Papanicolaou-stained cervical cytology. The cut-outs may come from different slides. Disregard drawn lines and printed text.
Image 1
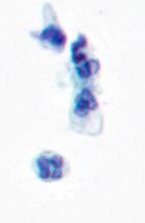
Finding: polymorphonuclear neutrophil(s)
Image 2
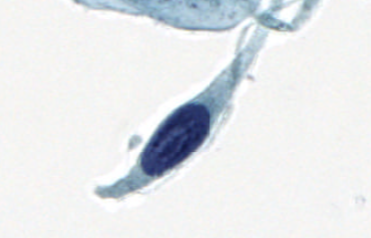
Finding: high-grade squamous intraepithelial lesion (HSIL)
Category: epithelial cell abnormality, squamous
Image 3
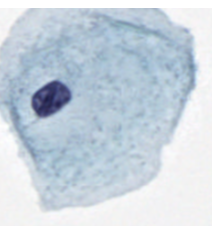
Finding: intermediate squamous cell(s)
Category: normal cellular component
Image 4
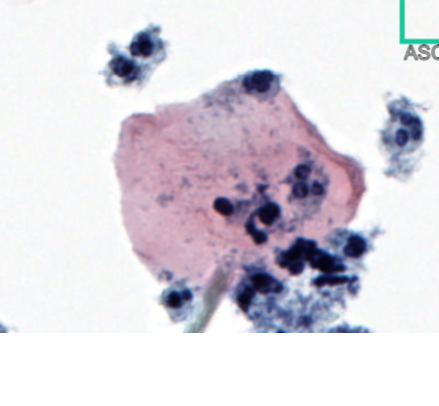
Finding: Gardnerella vaginalis (shift in flora suggestive of bacterial vaginosis)
Category: organism
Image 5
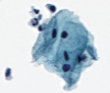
Finding: intermediate squamous cell(s)
Category: normal cellular component